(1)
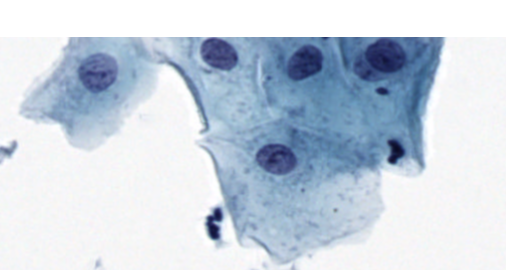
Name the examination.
Papanicolaou-stained cervical cytology.
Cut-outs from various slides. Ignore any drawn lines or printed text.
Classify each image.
Interpretation: intermediate squamous cell(s).
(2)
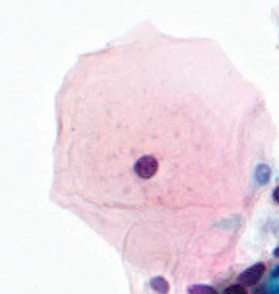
This shows superficial squamous cell(s).
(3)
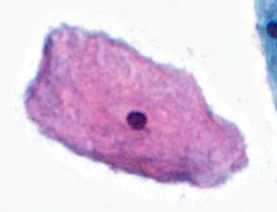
Read as superficial squamous cell(s).